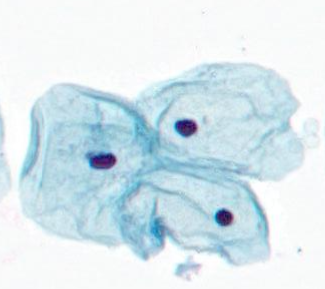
Cervical Pap test under the microscope.
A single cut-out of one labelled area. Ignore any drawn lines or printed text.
Finding: superficial squamous cell(s)
Category: normal cellular component